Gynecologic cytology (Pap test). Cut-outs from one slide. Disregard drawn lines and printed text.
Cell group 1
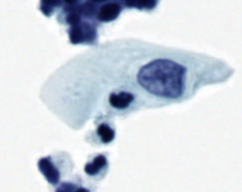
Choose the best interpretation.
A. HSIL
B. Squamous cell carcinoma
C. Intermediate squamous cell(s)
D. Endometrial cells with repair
C. Intermediate squamous cell(s)
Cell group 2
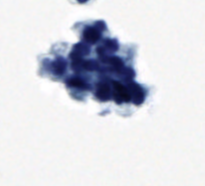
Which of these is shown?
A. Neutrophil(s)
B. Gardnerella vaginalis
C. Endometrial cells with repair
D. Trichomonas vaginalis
A. Neutrophil(s)